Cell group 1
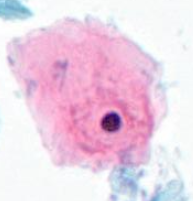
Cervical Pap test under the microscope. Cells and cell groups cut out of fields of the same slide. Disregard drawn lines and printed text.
Finding: superficial squamous cell(s)
Category: normal cellular component
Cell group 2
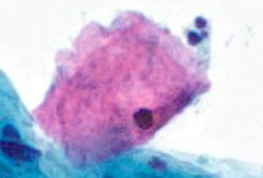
Finding: superficial squamous cell(s)
Category: normal cellular component
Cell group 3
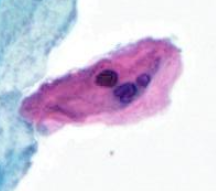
Finding: superficial squamous cell(s)
Category: normal cellular component
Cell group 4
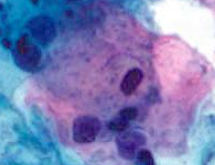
Finding: superficial squamous cell(s)
Category: normal cellular component
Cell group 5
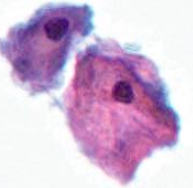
Finding: superficial squamous cell(s)
Category: normal cellular component
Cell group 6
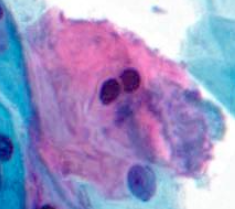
Finding: superficial squamous cell(s)
Category: normal cellular component